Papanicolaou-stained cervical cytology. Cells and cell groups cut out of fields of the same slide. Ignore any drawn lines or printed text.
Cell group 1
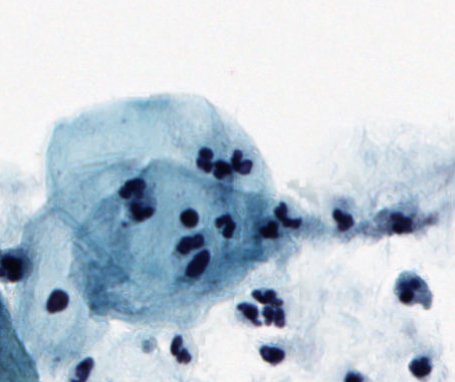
{"finding": "intermediate squamous cell(s)", "category": "normal cellular component"}
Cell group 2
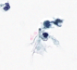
{"finding": "neutrophil(s)"}